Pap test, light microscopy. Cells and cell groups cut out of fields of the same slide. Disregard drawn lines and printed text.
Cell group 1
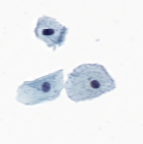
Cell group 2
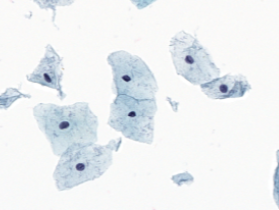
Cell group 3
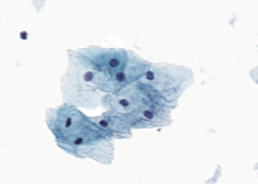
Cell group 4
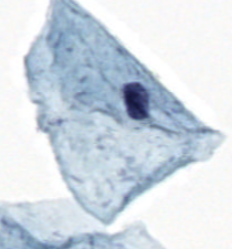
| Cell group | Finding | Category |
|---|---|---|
| 1 | intermediate squamous cell(s) | normal cellular component |
| 2 | intermediate squamous cell(s) | normal cellular component |
| 3 | intermediate squamous cell(s) | normal cellular component |
| 4 | intermediate squamous cell(s) | normal cellular component |